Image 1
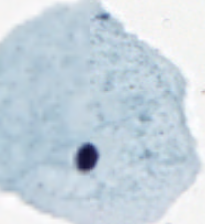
Papanicolaou-stained cervical cytology.
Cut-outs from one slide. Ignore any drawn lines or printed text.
Finding: superficial squamous cell(s)
Category: normal cellular component
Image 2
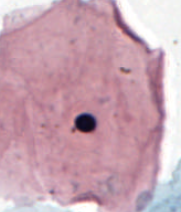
Finding: superficial squamous cell(s)
Category: normal cellular component
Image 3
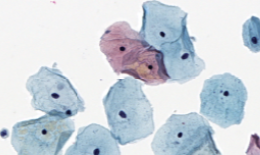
Finding: superficial squamous cell(s)
Category: normal cellular component
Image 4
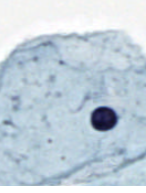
Finding: superficial squamous cell(s)
Category: normal cellular component
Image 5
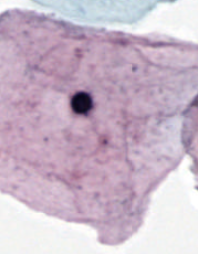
Finding: superficial squamous cell(s)
Category: normal cellular component